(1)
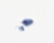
Cervical Pap test under the microscope.
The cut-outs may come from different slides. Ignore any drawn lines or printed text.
Read as Trichomonas vaginalis.
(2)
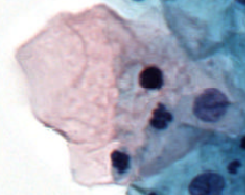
Seen here: superficial squamous cell(s) (category: normal cellular component).